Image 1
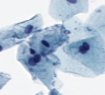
Papanicolaou-stained cervical cytology.
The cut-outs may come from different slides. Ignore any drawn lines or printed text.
Finding: fungal organisms morphologically consistent with Candida spp.
Category: organism
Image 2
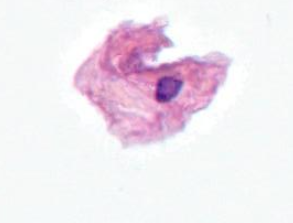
Finding: superficial squamous cell(s)
Category: normal cellular component